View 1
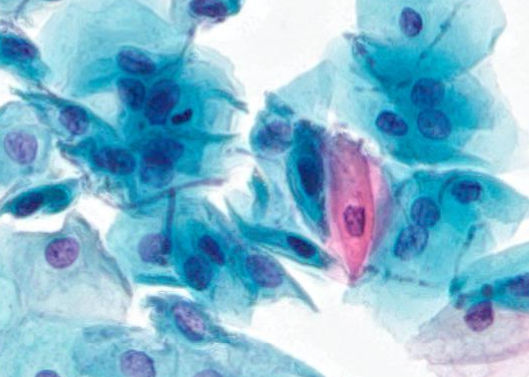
Cervical Pap test under the microscope.
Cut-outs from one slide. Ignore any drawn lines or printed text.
Interpretation: Candida spp.
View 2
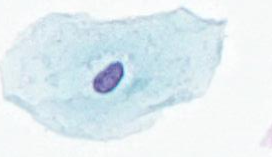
The finding here is intermediate squamous cell(s).